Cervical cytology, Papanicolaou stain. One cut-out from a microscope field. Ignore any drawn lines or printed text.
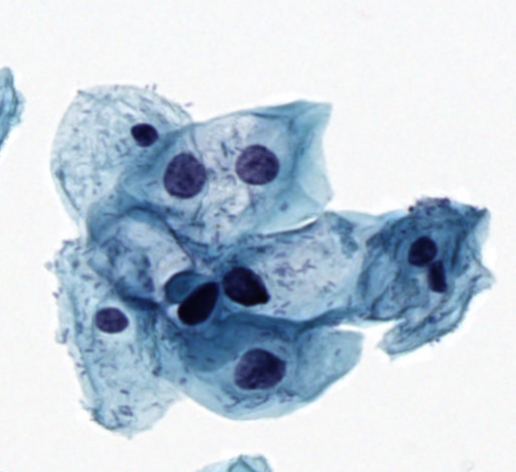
Read as ASC-US.